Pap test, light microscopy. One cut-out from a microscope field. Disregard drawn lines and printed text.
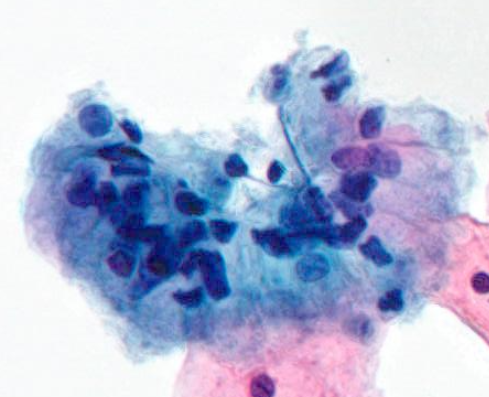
Read as endocervical glandular cell(s).